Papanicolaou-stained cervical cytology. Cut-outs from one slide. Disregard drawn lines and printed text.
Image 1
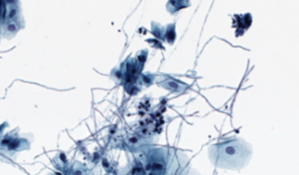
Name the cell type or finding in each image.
Candida spp.
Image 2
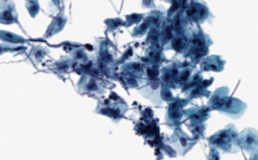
Read as Candida spp.
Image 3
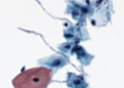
Candida spp.
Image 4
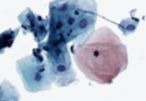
Candida spp. Category: organism.
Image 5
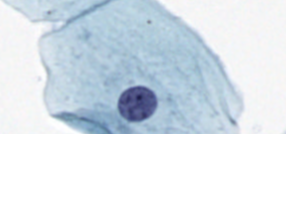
Intermediate squamous cell(s). Category: normal cellular component.